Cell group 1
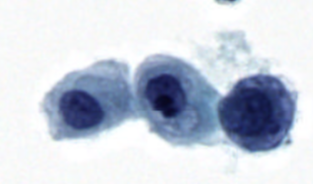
Cervical Pap test under the microscope.
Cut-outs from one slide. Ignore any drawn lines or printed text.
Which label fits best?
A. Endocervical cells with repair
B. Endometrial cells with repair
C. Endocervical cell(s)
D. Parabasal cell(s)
D. Parabasal cell(s)
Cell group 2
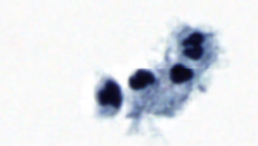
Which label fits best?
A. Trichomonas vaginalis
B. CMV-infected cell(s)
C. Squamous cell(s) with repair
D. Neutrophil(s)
D. Neutrophil(s)
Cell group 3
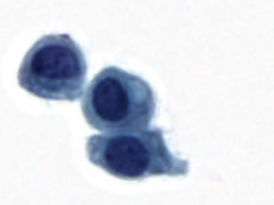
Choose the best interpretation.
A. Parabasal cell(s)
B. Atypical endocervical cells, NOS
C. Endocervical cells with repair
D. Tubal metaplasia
A. Parabasal cell(s)